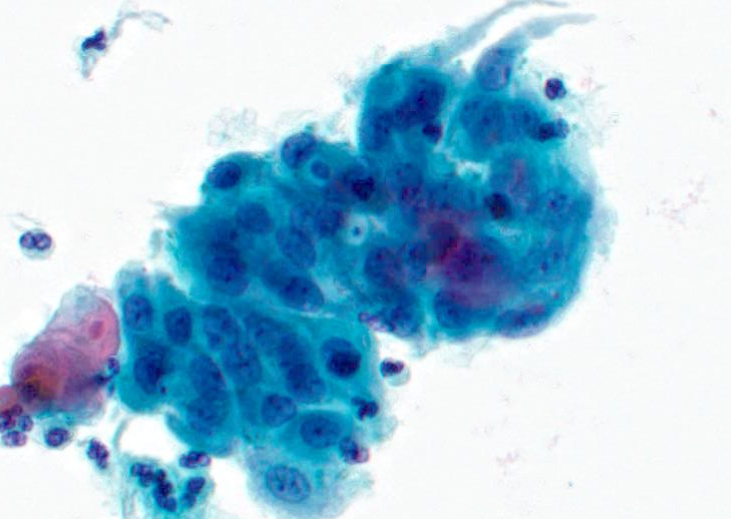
Pap test, light microscopy.
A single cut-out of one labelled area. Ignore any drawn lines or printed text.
Read as squamous metaplasia.